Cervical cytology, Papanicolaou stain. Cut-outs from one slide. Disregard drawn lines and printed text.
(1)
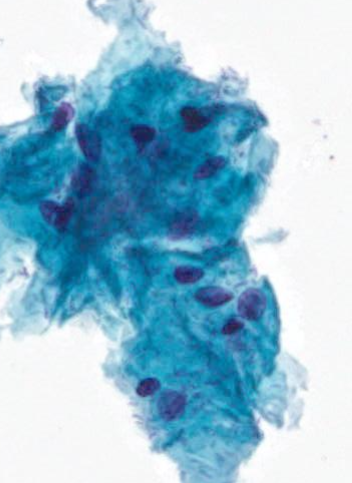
This shows intermediate squamous cell(s).
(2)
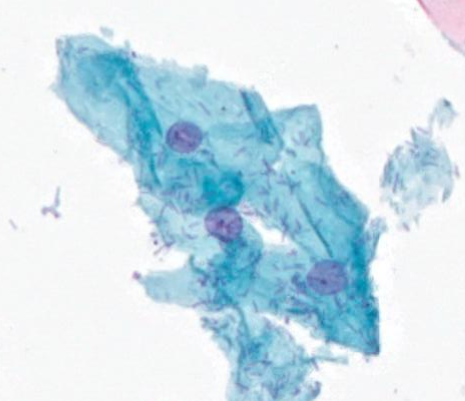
The finding here is intermediate squamous cell(s).
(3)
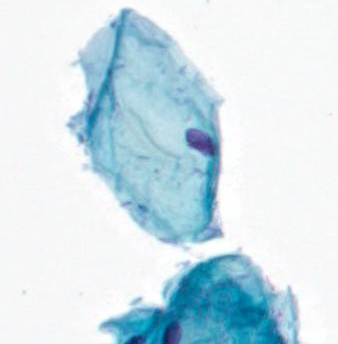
Intermediate squamous cell(s).
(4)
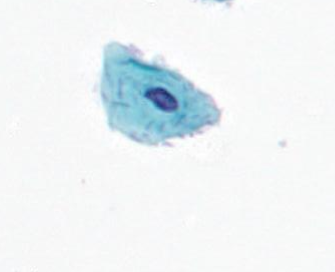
Intermediate squamous cell(s).